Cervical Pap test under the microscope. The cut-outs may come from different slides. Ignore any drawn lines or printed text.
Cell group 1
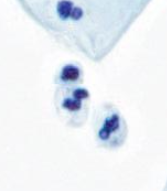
Neutrophil(s).
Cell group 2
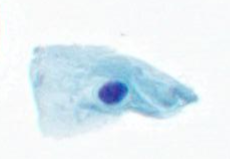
This shows intermediate squamous cell(s).
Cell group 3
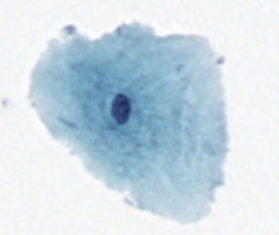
Interpretation: superficial squamous cell(s).
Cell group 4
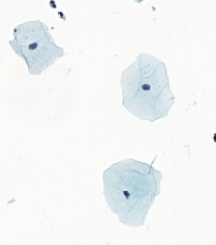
This shows intermediate squamous cell(s).
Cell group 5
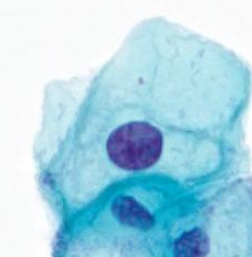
The finding here is low-grade squamous intraepithelial lesion (LSIL).
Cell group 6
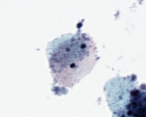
The finding here is Gardnerella vaginalis.
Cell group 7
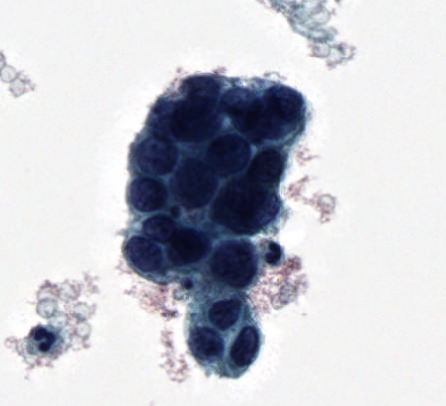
Interpretation: atypical glandular cells, not otherwise specified (AGC-NOS).
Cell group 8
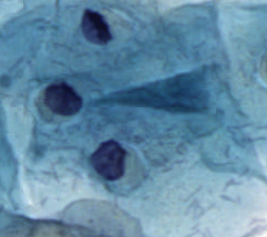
Read as ASC-US.